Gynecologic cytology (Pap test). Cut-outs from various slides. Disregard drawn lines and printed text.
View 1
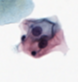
The finding here is low-grade squamous intraepithelial lesion (LSIL).
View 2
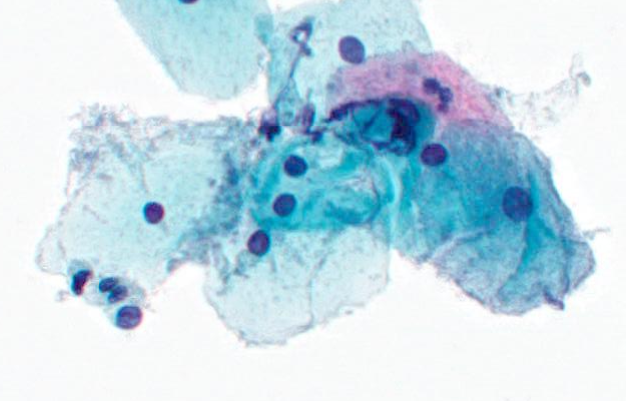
Shift in flora suggestive of bacterial vaginosis.
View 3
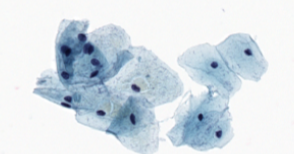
Seen here: superficial squamous cell(s) (category: normal cellular component).
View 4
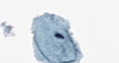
Superficial squamous cell(s).
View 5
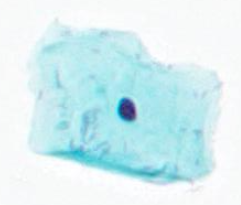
Seen here: superficial squamous cell(s) (category: normal cellular component).
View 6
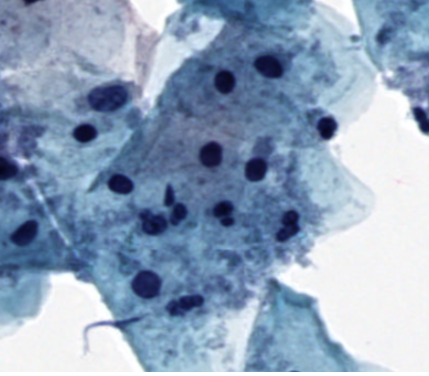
Shift in flora suggestive of bacterial vaginosis.
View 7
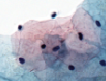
Superficial squamous cell(s). Category: normal cellular component.
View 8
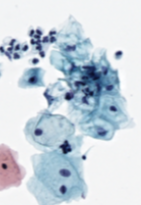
Seen here: fungal organisms morphologically consistent with Candida spp. (category: organism).